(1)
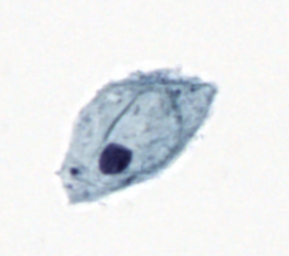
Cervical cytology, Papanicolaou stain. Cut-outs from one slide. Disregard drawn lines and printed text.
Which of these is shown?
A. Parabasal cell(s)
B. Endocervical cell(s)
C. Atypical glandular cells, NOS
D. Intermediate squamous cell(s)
D. Intermediate squamous cell(s)
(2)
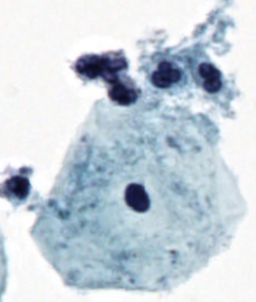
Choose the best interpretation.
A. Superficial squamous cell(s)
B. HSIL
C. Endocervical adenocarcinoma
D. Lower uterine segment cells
A. Superficial squamous cell(s)
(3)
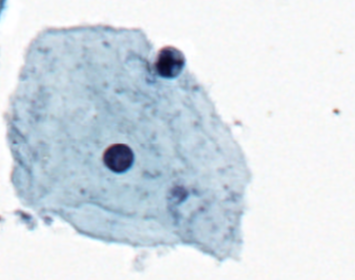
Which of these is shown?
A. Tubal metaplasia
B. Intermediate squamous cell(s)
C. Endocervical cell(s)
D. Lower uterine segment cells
B. Intermediate squamous cell(s)